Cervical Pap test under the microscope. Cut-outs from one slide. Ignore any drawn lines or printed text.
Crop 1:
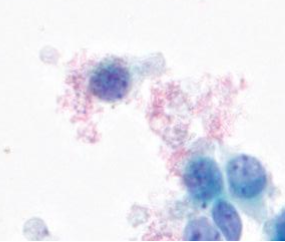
The finding here is high-grade squamous intraepithelial lesion (HSIL).
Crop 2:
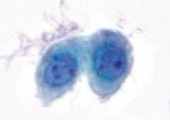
High-grade squamous intraepithelial lesion (HSIL).
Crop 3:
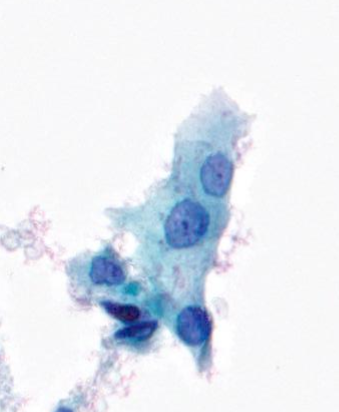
Interpretation: high-grade squamous intraepithelial lesion (HSIL).